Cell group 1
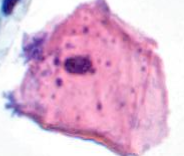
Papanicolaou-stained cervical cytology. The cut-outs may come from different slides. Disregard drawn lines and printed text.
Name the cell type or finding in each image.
Superficial squamous cell(s). Category: normal cellular component.
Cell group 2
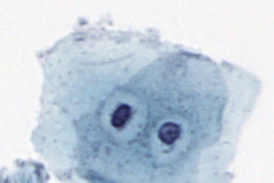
Squamous cell(s) with a perinuclear halo.